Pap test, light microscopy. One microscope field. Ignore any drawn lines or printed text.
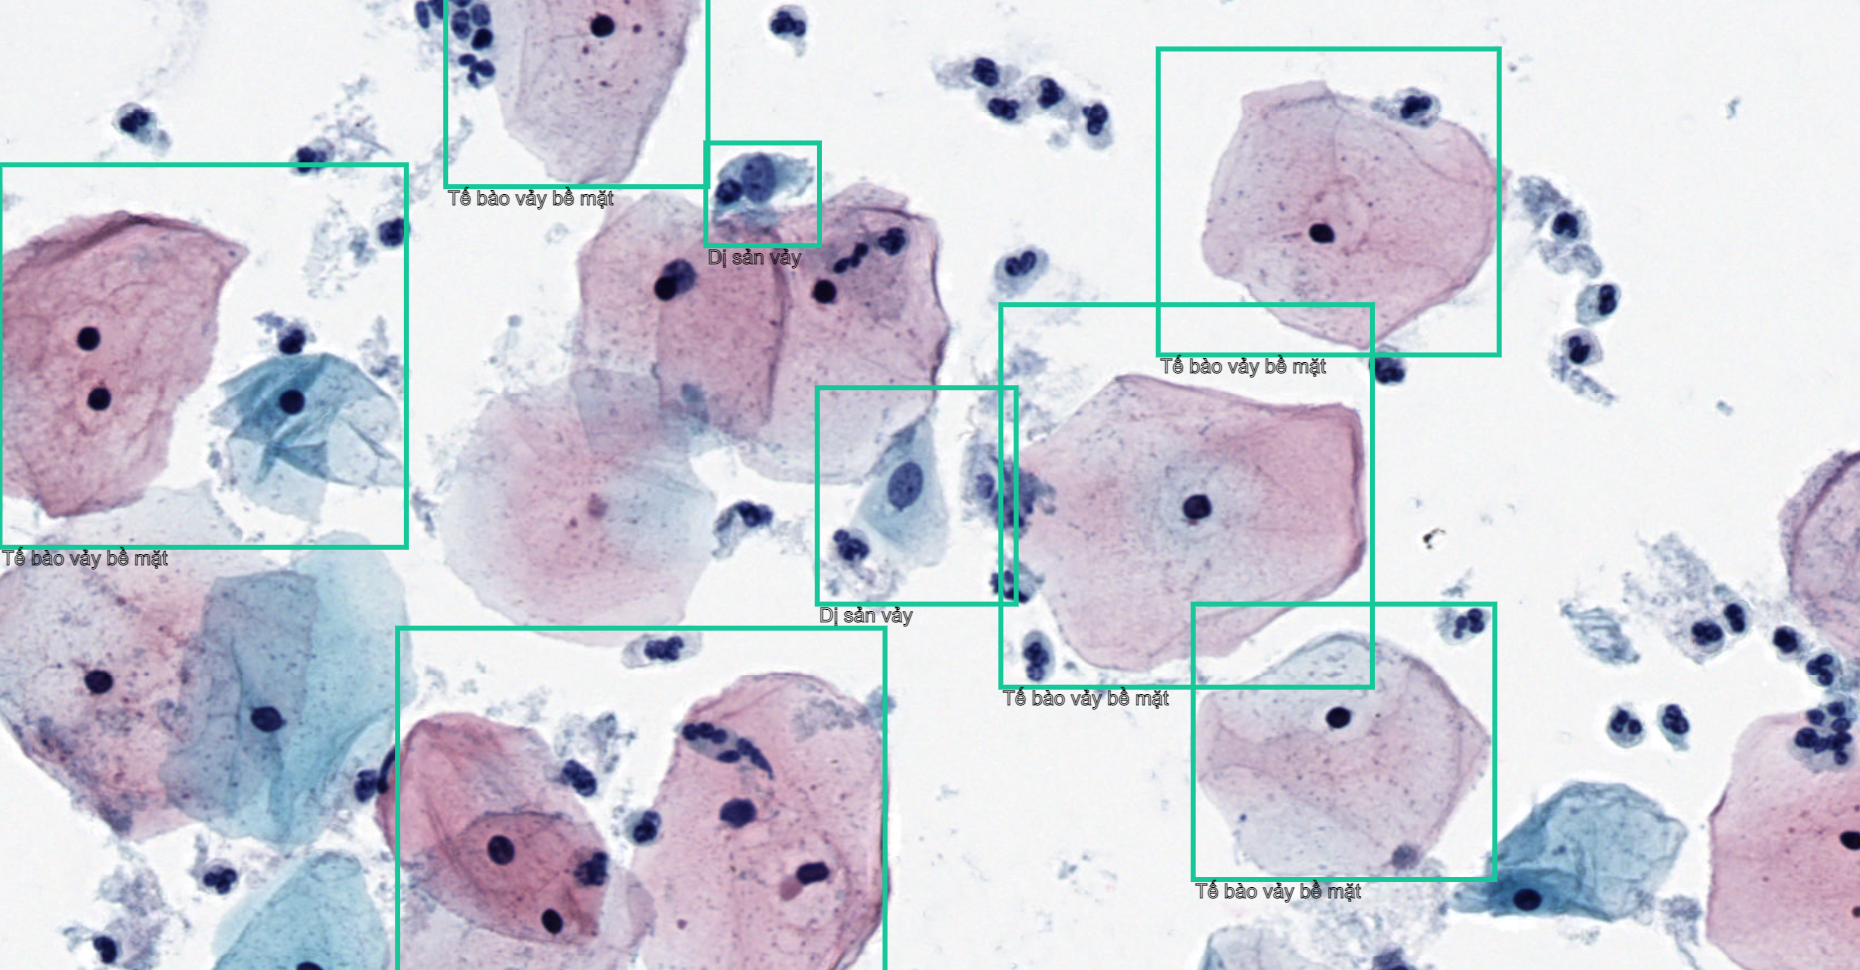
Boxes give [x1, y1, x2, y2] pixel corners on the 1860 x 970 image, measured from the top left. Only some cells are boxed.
Superficial squamous cell(s) at [0, 165, 406, 547]
Superficial squamous cell(s) at [398, 628, 885, 970]
Neutrophil(s) at [583, 589, 824, 860]
Neutrophil(s) at [889, 3, 1132, 174]
Superficial squamous cell(s) at [1158, 49, 1499, 355]
Neutrophil(s) at [1539, 200, 1661, 418]